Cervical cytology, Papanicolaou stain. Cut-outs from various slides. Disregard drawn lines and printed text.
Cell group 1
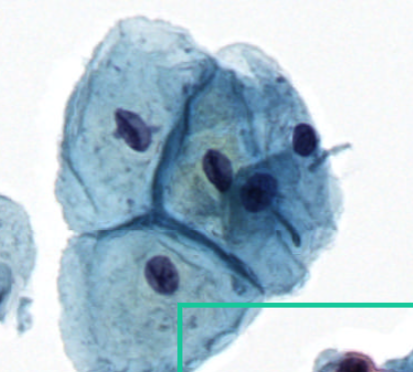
Finding: intermediate squamous cell(s)
Category: normal cellular component
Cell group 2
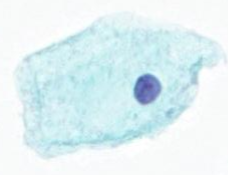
Finding: intermediate squamous cell(s)
Category: normal cellular component
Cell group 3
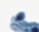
Finding: Trichomonas vaginalis
Category: organism